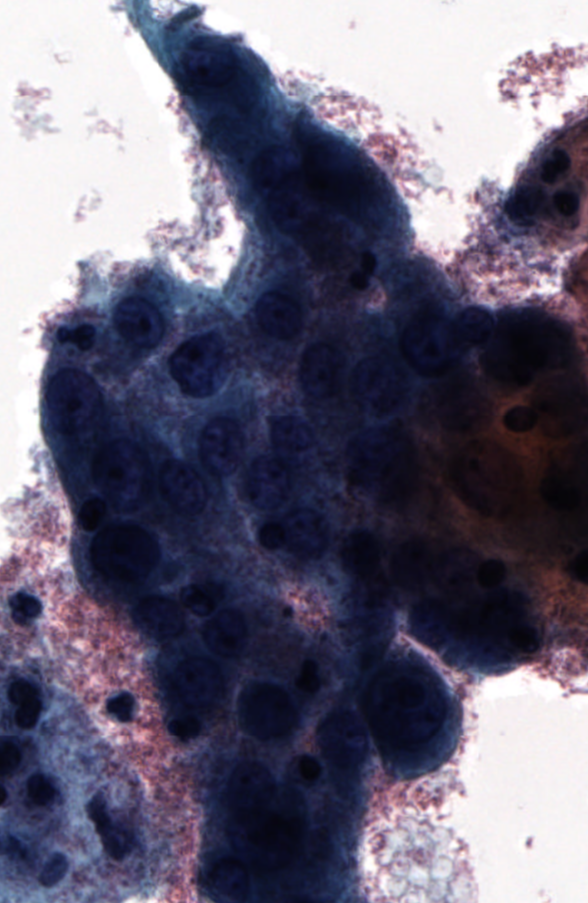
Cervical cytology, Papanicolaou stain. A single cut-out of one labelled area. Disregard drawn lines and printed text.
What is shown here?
Cell(s) infected with herpes simplex virus (HSV).